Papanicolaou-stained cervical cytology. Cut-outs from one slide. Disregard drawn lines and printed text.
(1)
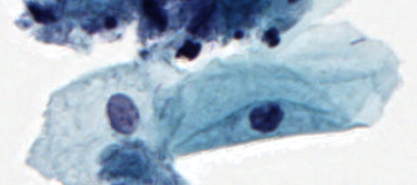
Read as intermediate squamous cell(s).
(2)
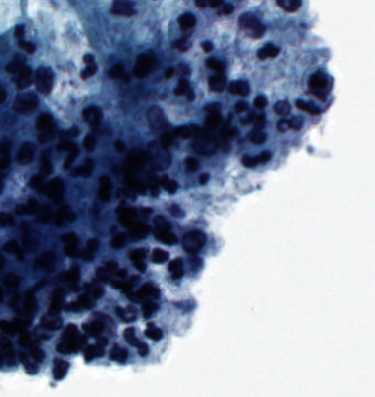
Polymorphonuclear neutrophil(s).